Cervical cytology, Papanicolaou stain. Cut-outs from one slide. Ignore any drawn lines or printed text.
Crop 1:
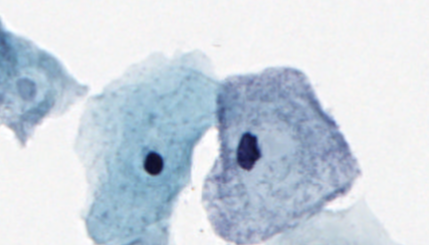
Superficial squamous cell(s). Category: normal cellular component.
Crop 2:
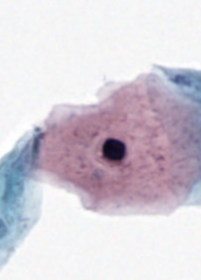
Read as superficial squamous cell(s).
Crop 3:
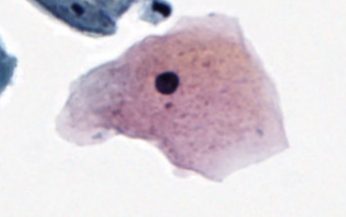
Read as superficial squamous cell(s).
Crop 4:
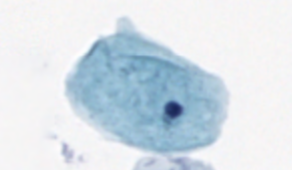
The finding here is superficial squamous cell(s).
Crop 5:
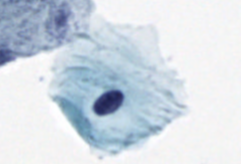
The finding here is superficial squamous cell(s).
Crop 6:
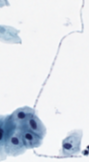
The finding here is fungal organisms morphologically consistent with Candida spp.